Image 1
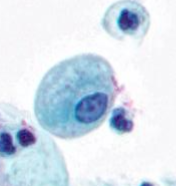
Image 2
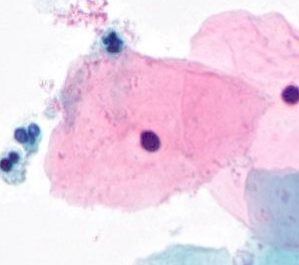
Gynecologic cytology (Pap test).
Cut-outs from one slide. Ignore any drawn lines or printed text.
{"image_1": "parabasal cell(s)", "image_2": "superficial squamous cell(s)"}